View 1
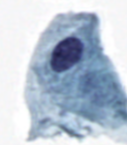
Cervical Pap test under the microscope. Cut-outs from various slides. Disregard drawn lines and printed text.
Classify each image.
Intermediate squamous cell(s).
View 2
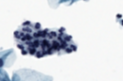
This shows neutrophil(s).